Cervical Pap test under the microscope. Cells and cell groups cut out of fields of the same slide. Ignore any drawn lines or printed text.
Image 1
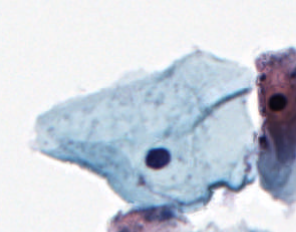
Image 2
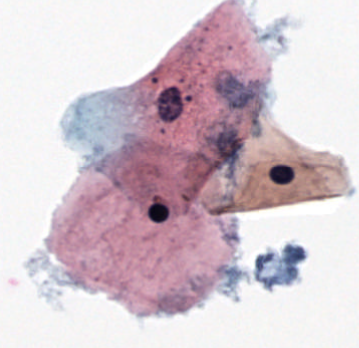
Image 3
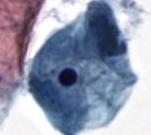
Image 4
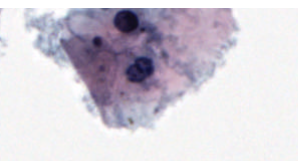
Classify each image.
Image 1: superficial squamous cell(s)
Image 2: superficial squamous cell(s)
Image 3: intermediate squamous cell(s)
Image 4: superficial squamous cell(s)